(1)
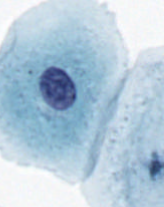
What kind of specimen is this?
Papanicolaou-stained cervical cytology.
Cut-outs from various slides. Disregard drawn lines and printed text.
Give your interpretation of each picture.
Seen here: intermediate squamous cell(s) (category: normal cellular component).
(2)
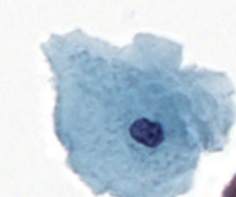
This shows superficial squamous cell(s).
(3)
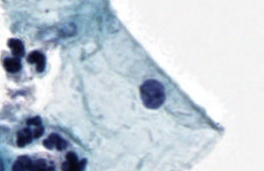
Intermediate squamous cell(s).
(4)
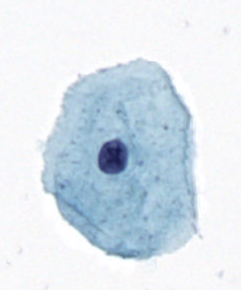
Intermediate squamous cell(s).
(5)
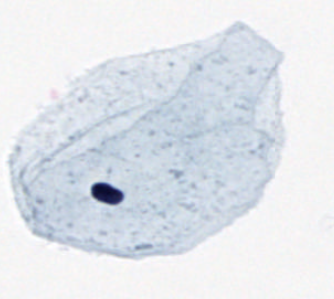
Read as superficial squamous cell(s).
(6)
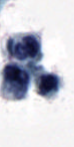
Interpretation: neutrophil(s).
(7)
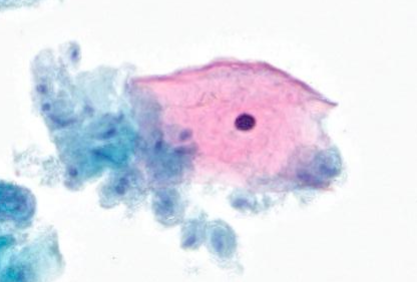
Trichomonas vaginalis. Category: organism.
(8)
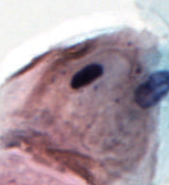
This shows superficial squamous cell(s).